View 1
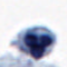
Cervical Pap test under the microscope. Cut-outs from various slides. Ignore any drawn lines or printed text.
The finding here is neutrophil(s).
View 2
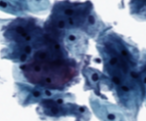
Seen here: Gardnerella vaginalis (category: organism).
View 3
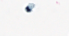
The finding here is neutrophil(s).
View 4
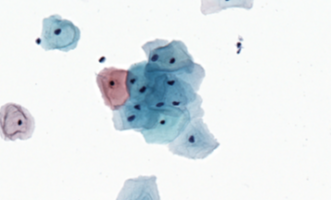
Read as superficial squamous cell(s).
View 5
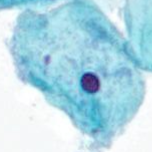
The finding here is intermediate squamous cell(s).
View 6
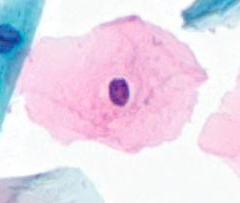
Superficial squamous cell(s).